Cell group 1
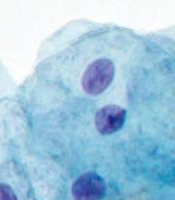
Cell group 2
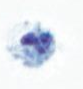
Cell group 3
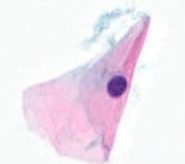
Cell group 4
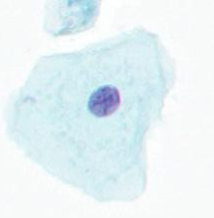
Cervical Pap test under the microscope.
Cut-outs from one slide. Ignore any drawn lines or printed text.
Cell group 1: intermediate squamous cell(s)
Cell group 2: polymorphonuclear neutrophil(s)
Cell group 3: superficial squamous cell(s)
Cell group 4: intermediate squamous cell(s)